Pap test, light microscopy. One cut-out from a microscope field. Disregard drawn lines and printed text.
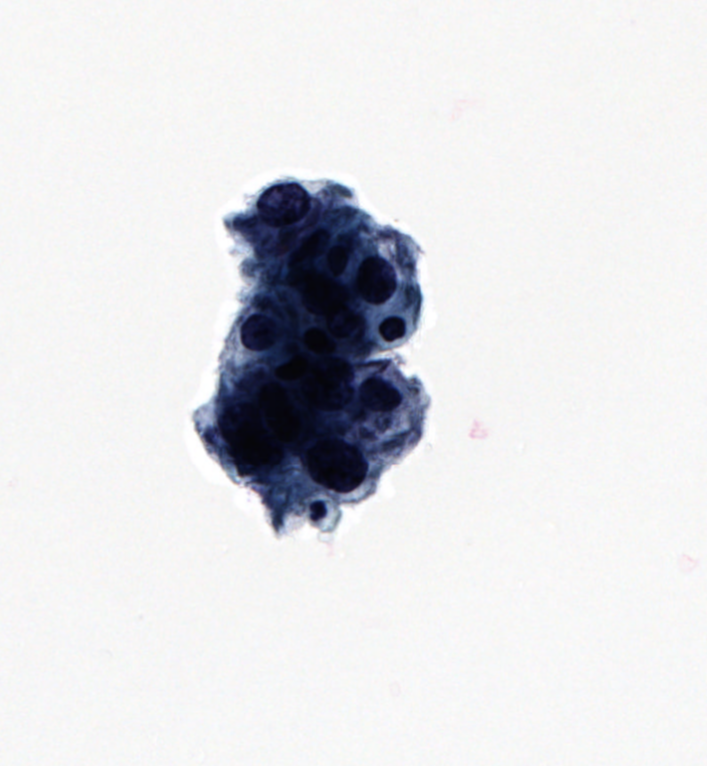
{"finding": "LSIL", "category": "epithelial cell abnormality, squamous"}